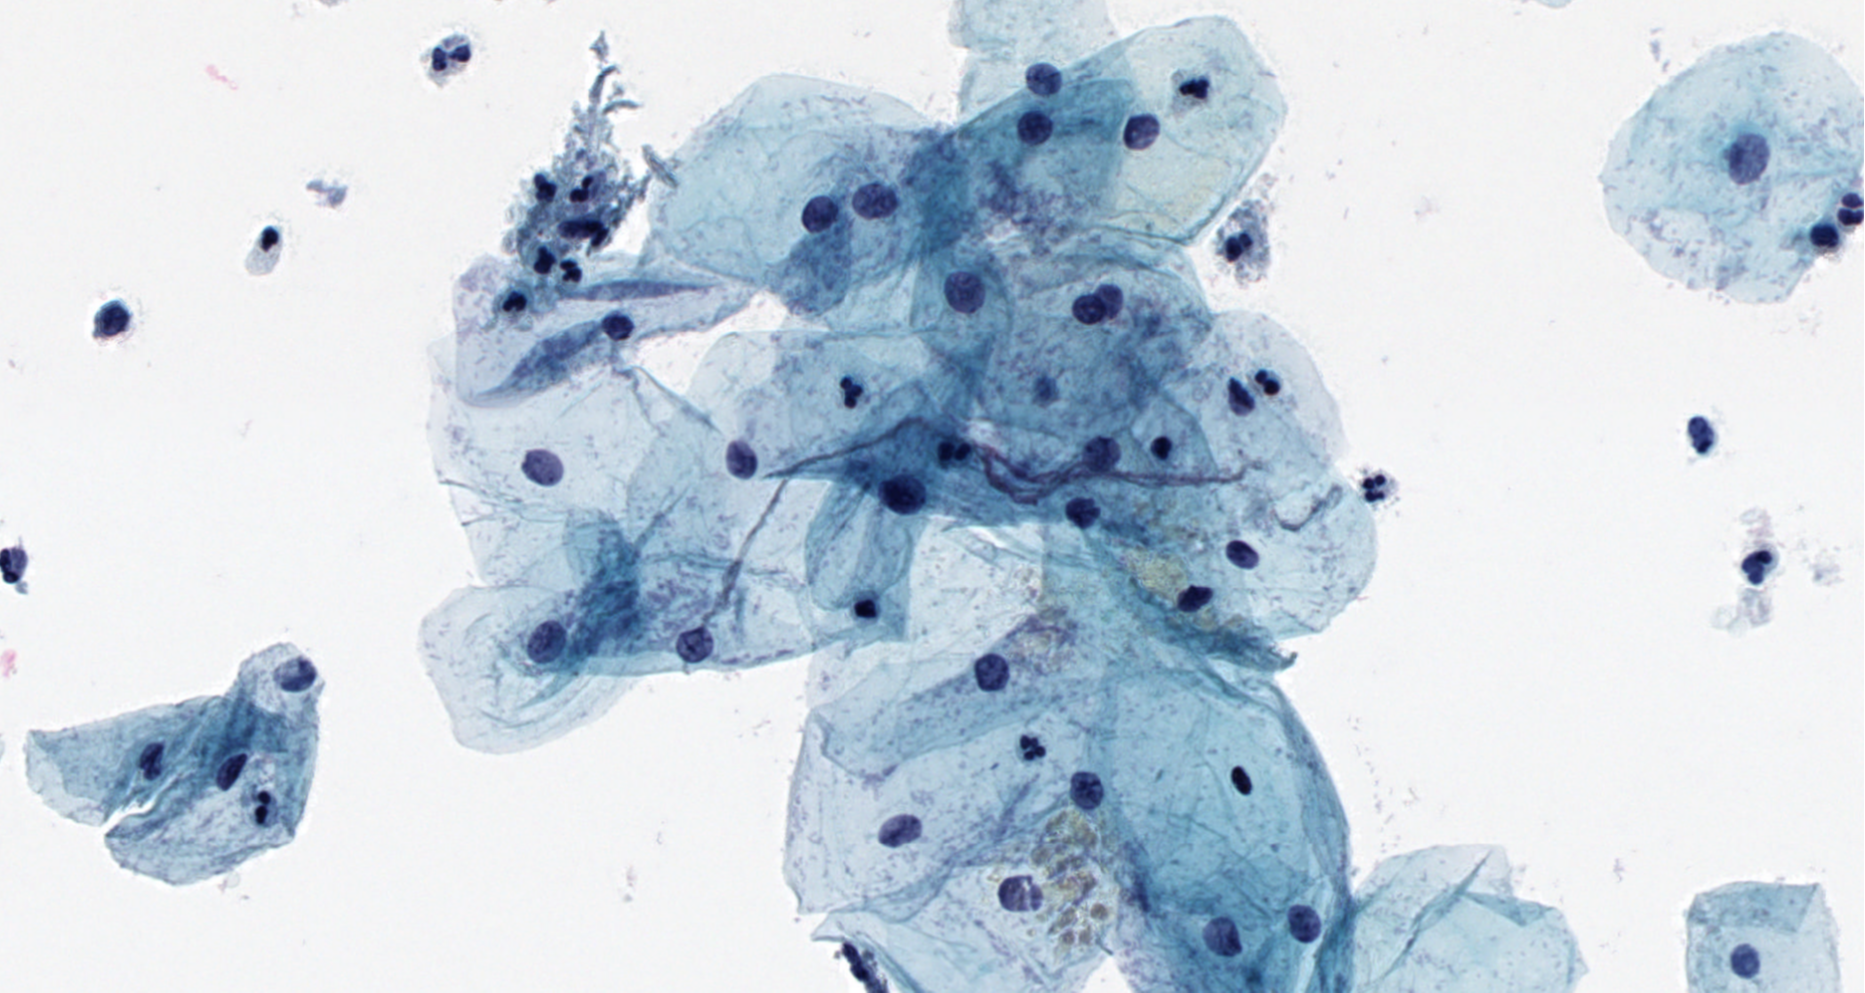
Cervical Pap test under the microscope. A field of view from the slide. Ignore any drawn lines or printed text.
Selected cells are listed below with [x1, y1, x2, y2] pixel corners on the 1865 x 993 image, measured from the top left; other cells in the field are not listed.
Intermediate squamous cell(s) at [0, 605, 370, 918]
Intermediate squamous cell(s) at [383, 303, 776, 629]
Intermediate squamous cell(s) at [644, 18, 953, 318]
Intermediate squamous cell(s) at [760, 682, 1142, 964]
Intermediate squamous cell(s) at [761, 396, 1054, 656]
Intermediate squamous cell(s) at [944, 0, 1328, 276]
Intermediate squamous cell(s) at [1602, 0, 1865, 353]